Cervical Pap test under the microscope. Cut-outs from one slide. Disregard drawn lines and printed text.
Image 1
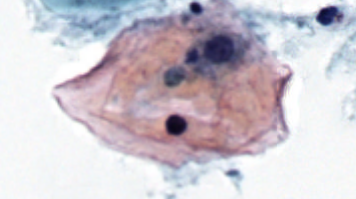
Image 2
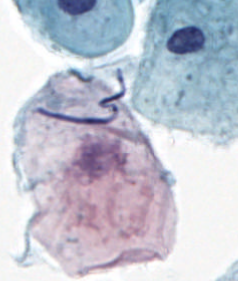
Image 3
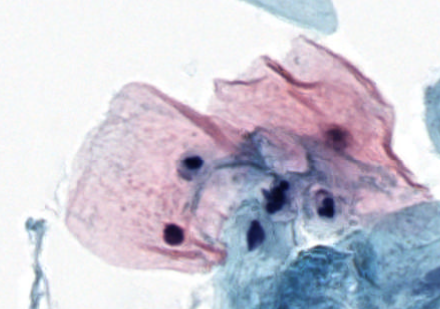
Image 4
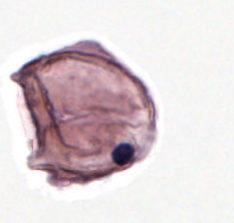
Image 1: superficial squamous cell(s)
Image 2: superficial squamous cell(s)
Image 3: superficial squamous cell(s)
Image 4: superficial squamous cell(s)